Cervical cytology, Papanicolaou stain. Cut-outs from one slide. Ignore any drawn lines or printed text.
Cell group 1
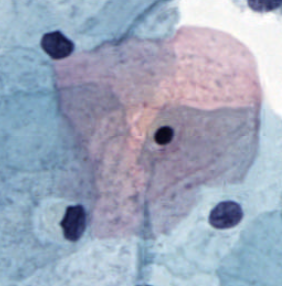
{"finding": "intermediate squamous cell(s)", "category": "normal cellular component"}
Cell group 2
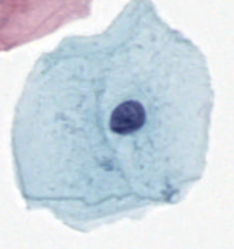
{"finding": "intermediate squamous cell(s)", "category": "normal cellular component"}
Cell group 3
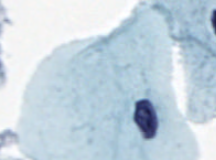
{"finding": "intermediate squamous cell(s)", "category": "normal cellular component"}